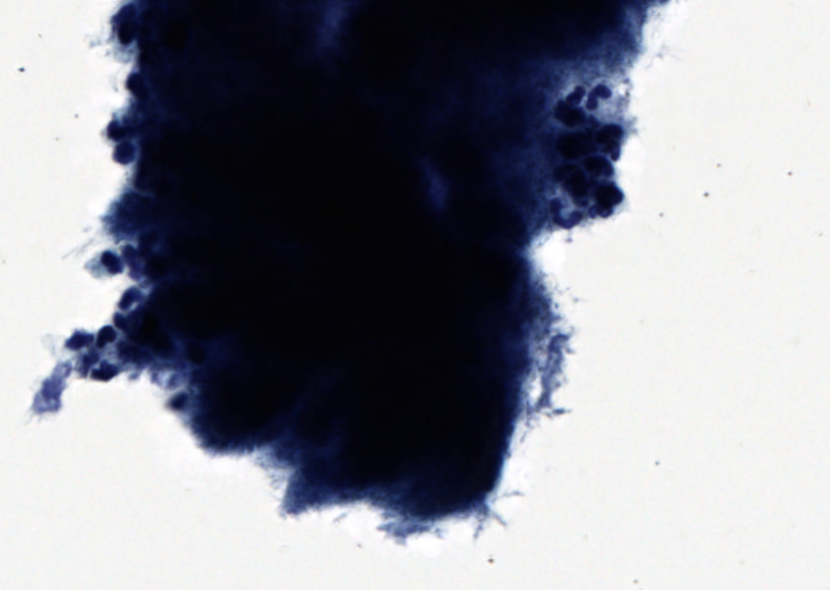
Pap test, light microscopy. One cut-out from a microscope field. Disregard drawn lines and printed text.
Finding: bacteria morphologically consistent with Actinomyces spp.
Category: organism